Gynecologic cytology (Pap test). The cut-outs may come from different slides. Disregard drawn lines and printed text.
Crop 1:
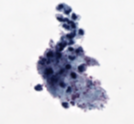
Finding: shift in flora suggestive of bacterial vaginosis
Category: organism
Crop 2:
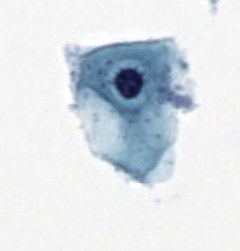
Finding: intermediate squamous cell(s)
Category: normal cellular component